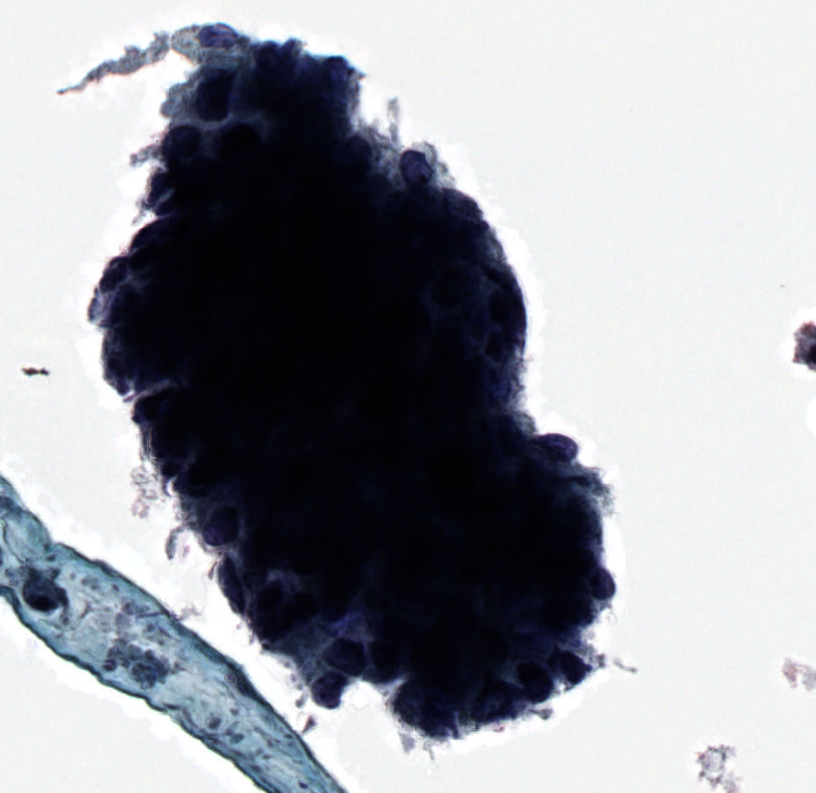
Gynecologic cytology (Pap test).
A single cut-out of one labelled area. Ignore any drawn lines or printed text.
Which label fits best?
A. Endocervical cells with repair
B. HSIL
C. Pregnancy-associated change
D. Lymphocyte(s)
B. HSIL